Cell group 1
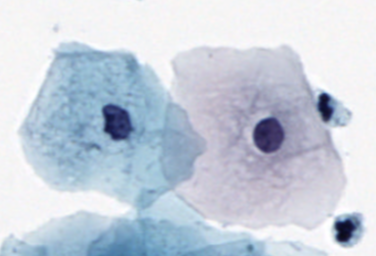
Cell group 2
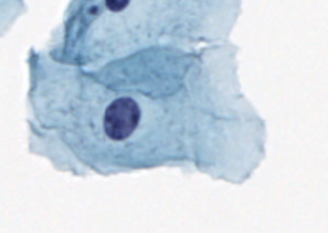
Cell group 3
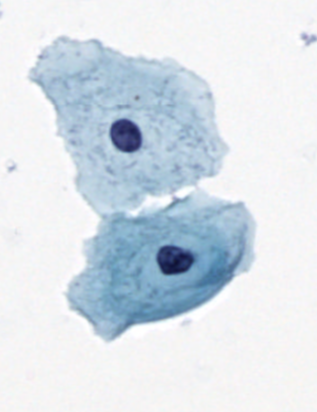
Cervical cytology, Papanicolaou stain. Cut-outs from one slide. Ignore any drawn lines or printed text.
Cell group 1: intermediate squamous cell(s)
Cell group 2: intermediate squamous cell(s)
Cell group 3: intermediate squamous cell(s)